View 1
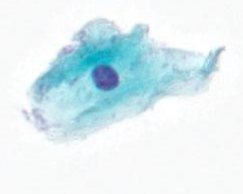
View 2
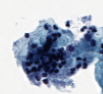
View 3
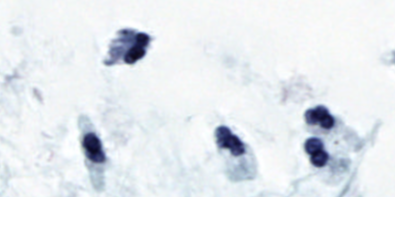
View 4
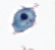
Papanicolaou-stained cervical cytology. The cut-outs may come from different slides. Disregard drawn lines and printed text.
{"view_1": "intermediate squamous cell(s)", "view_2": "neutrophil(s)", "view_3": "neutrophil(s)", "view_4": "parabasal cell(s)"}